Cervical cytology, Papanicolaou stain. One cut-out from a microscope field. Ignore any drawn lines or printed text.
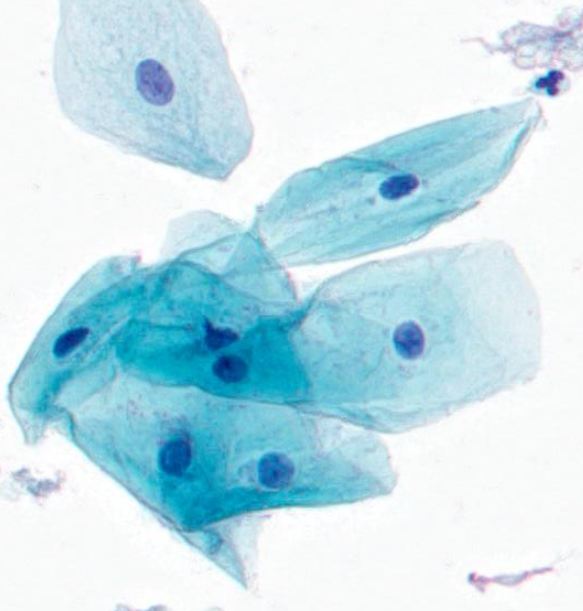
Finding: intermediate squamous cell(s)
Category: normal cellular component